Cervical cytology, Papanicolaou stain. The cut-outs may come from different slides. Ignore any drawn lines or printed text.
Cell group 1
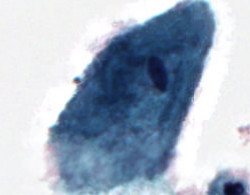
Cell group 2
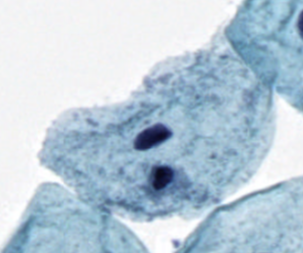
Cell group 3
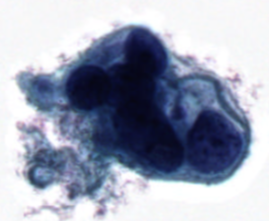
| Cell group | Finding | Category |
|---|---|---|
| 1 | superficial squamous cell(s) | normal cellular component |
| 2 | intermediate squamous cell(s) | normal cellular component |
| 3 | adenocarcinoma, NOS | epithelial cell abnormality, glandular |